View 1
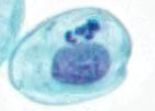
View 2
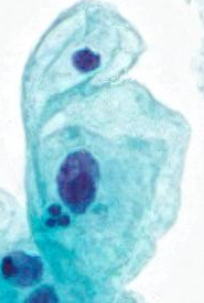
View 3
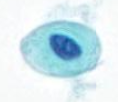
Papanicolaou-stained cervical cytology.
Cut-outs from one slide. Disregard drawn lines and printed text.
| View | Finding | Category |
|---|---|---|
| 1 | ASC-H | epithelial cell abnormality, squamous |
| 2 | LSIL | epithelial cell abnormality, squamous |
| 3 | ASC-H | epithelial cell abnormality, squamous |